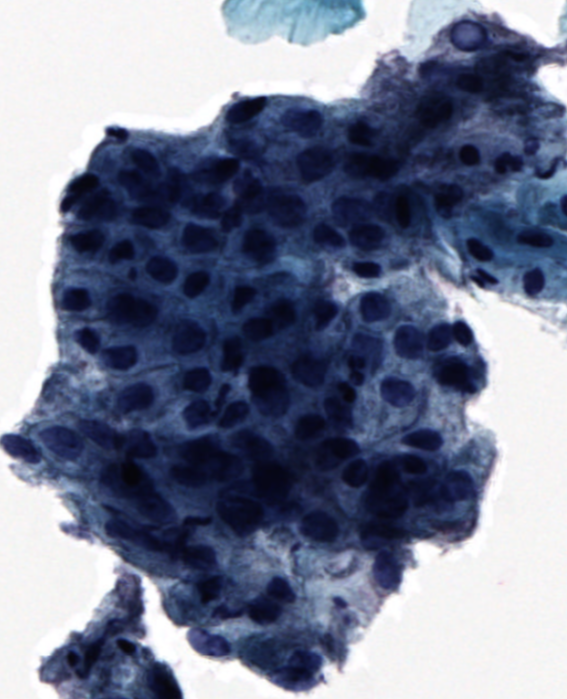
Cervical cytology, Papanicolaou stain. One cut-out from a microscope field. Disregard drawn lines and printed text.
Finding: endocervical glandular cell(s)
Category: normal cellular component